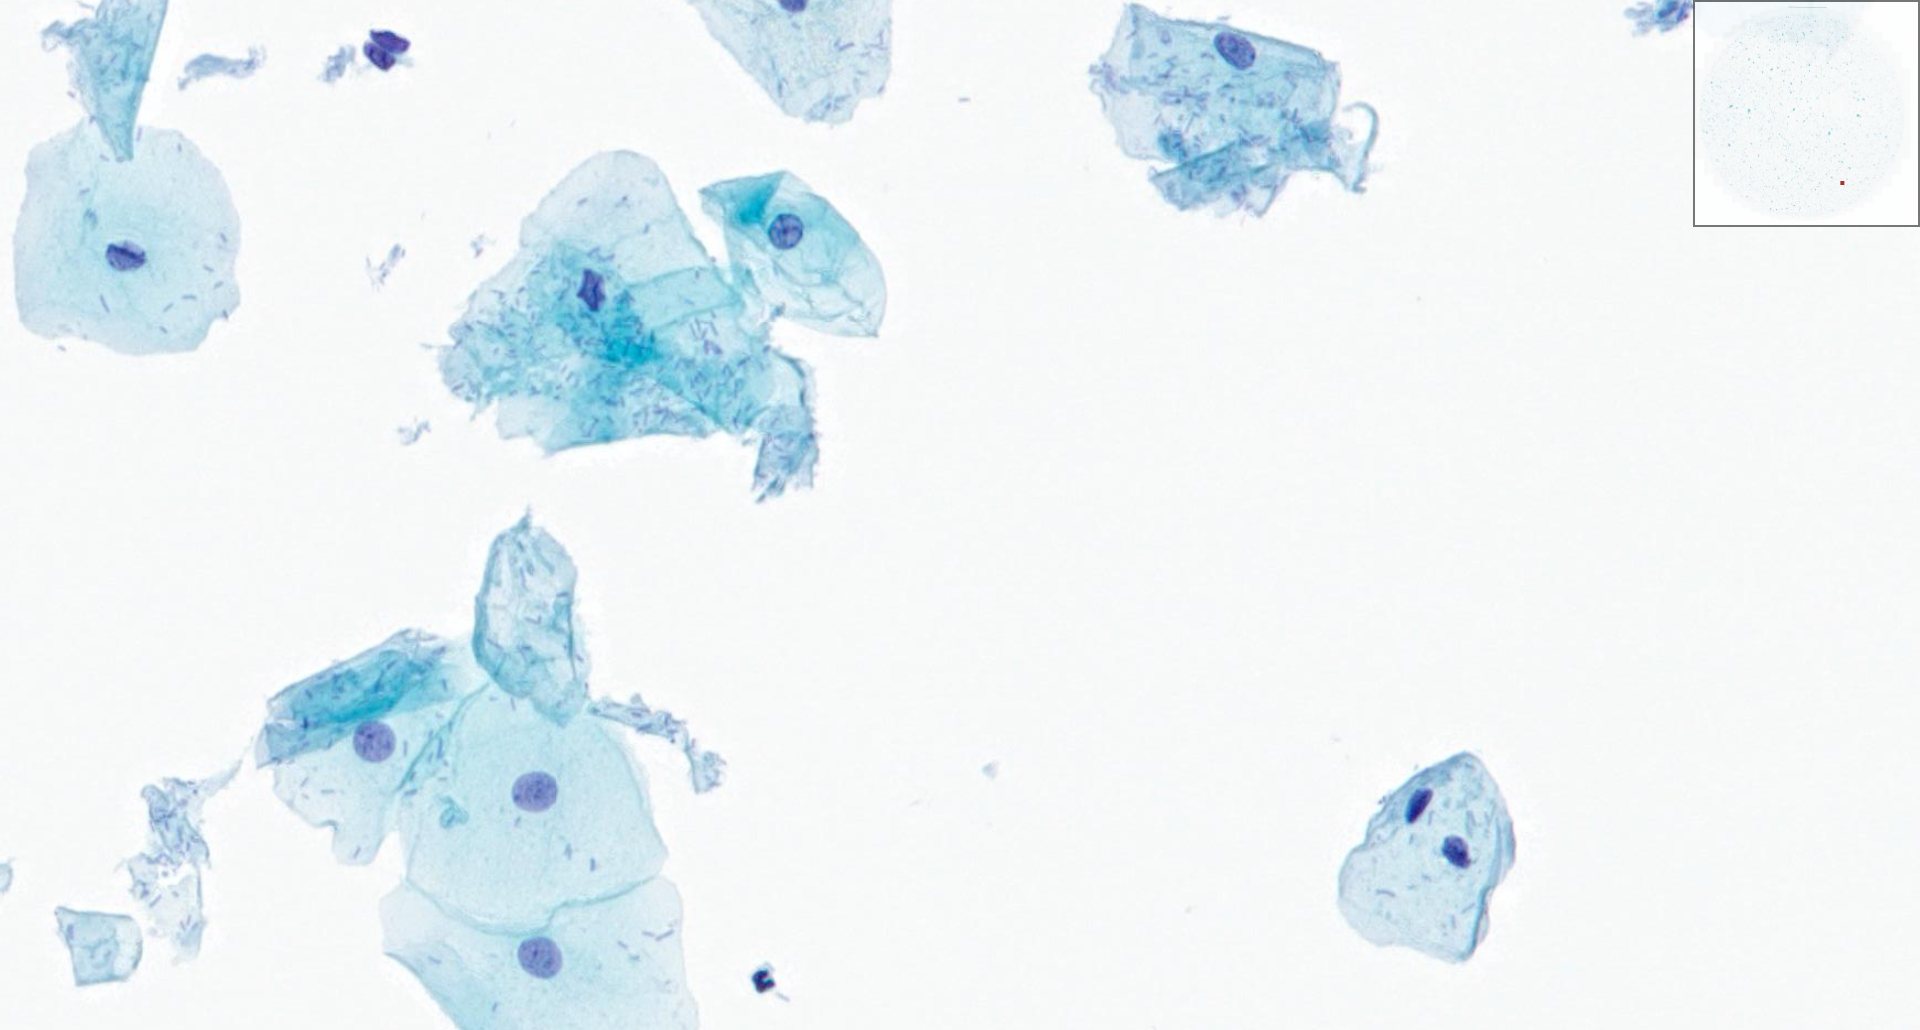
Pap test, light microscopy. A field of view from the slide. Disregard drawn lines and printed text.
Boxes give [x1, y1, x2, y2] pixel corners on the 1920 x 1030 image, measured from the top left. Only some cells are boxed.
Intermediate squamous cell(s) at [0, 103, 305, 369]
Intermediate squamous cell(s) at [226, 618, 703, 950]
Intermediate squamous cell(s) at [678, 149, 920, 363]
Intermediate squamous cell(s) at [1073, 0, 1431, 277]
Intermediate squamous cell(s) at [1297, 702, 1551, 986]